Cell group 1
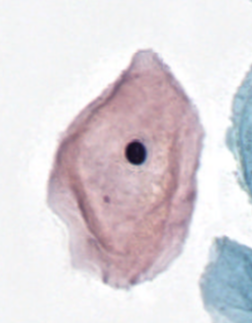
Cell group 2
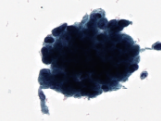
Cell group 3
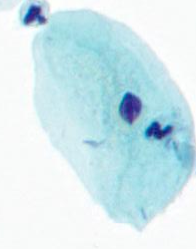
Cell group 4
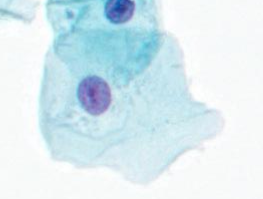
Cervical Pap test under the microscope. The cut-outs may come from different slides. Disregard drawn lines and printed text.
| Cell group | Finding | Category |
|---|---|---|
| 1 | superficial squamous cell(s) | normal cellular component |
| 2 | high-grade squamous intraepithelial lesion (HSIL) | epithelial cell abnormality, squamous |
| 3 | superficial squamous cell(s) | normal cellular component |
| 4 | intermediate squamous cell(s) | normal cellular component |